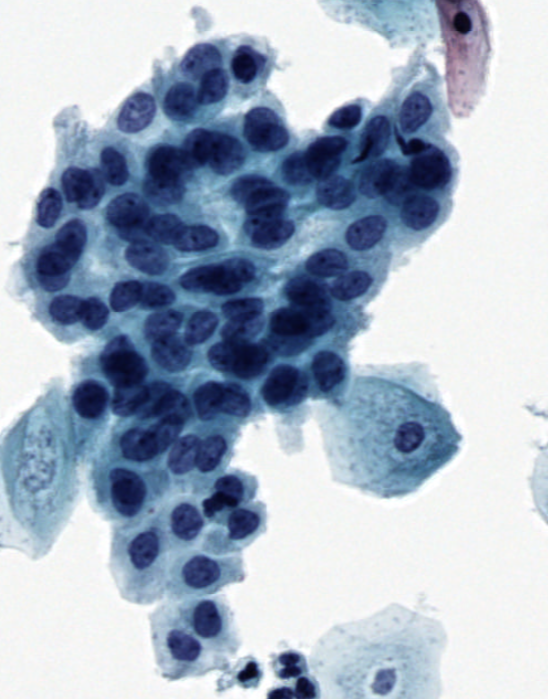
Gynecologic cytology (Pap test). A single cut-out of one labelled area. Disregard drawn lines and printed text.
Squamous cell(s) with repair. Category: non-neoplastic finding.